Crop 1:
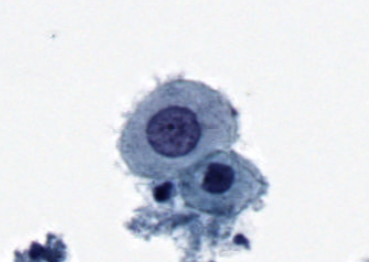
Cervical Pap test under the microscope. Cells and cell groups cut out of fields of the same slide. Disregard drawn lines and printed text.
Read as parabasal cell(s).
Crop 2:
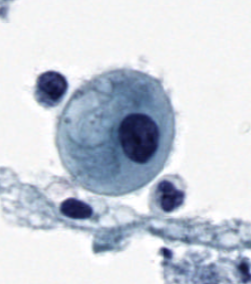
Seen here: parabasal cell(s) (category: normal cellular component).
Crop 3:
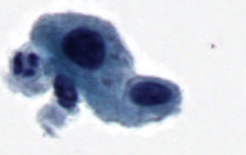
Squamous metaplasia. Category: non-neoplastic finding.
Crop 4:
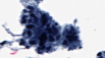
The finding here is polymorphonuclear neutrophil(s).
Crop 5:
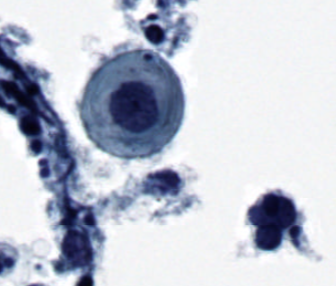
Parabasal cell(s). Category: normal cellular component.